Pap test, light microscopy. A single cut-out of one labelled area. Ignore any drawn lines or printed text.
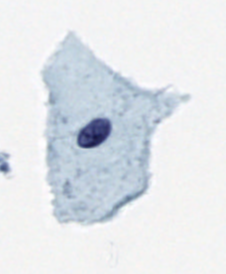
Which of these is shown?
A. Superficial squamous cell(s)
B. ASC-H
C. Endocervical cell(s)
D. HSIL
A. Superficial squamous cell(s)